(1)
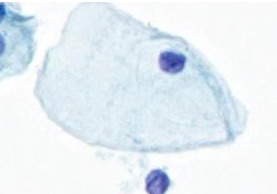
Pap test, light microscopy.
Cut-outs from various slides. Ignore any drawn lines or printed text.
Intermediate squamous cell(s). Category: normal cellular component.
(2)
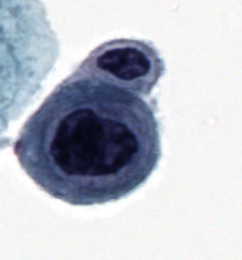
Seen here: high-grade squamous intraepithelial lesion (HSIL) (category: epithelial cell abnormality, squamous).
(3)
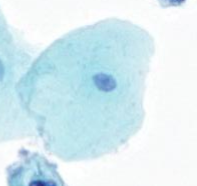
This shows intermediate squamous cell(s).
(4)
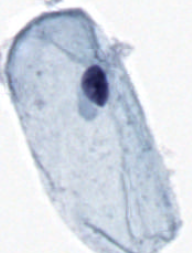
Seen here: intermediate squamous cell(s) (category: normal cellular component).
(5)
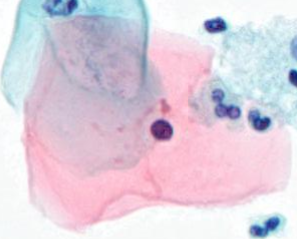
Superficial squamous cell(s).
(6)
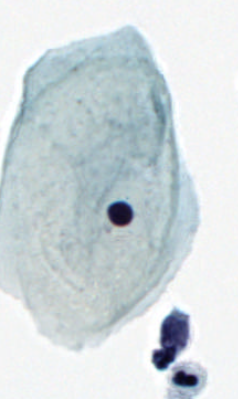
Read as superficial squamous cell(s).
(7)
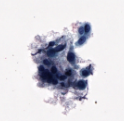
Read as parabasal cell(s).
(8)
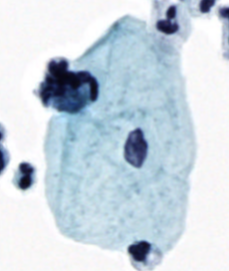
Read as intermediate squamous cell(s).